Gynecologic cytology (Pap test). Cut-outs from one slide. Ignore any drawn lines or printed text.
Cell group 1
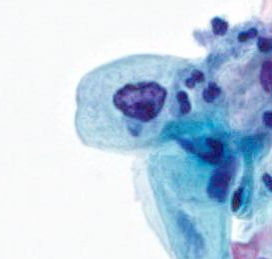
{"finding": "LSIL", "category": "epithelial cell abnormality, squamous"}
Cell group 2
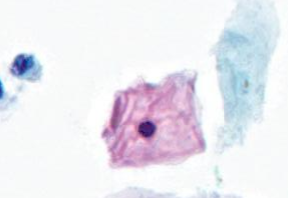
{"finding": "superficial squamous cell(s)", "category": "normal cellular component"}